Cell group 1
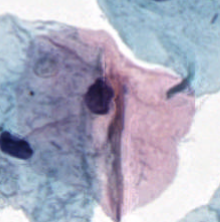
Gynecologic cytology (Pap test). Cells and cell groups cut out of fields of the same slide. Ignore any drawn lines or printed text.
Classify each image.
This shows superficial squamous cell(s).
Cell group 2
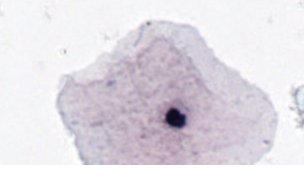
Superficial squamous cell(s). Category: normal cellular component.
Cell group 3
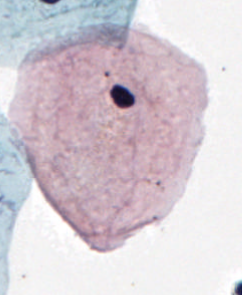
Seen here: superficial squamous cell(s) (category: normal cellular component).